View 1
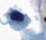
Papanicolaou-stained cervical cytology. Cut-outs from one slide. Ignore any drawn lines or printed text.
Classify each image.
This shows atypical squamous cells, cannot exclude HSIL (ASC-H).
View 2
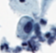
This shows atypical squamous cells, cannot exclude HSIL (ASC-H).
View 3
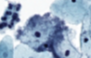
The finding here is Gardnerella vaginalis.
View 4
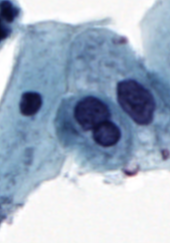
ASC-US. Category: epithelial cell abnormality, squamous.
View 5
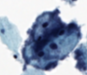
Read as Gardnerella vaginalis.